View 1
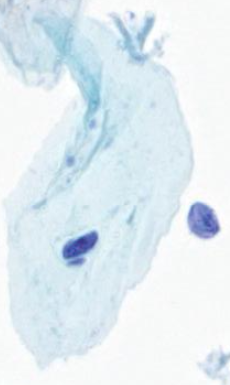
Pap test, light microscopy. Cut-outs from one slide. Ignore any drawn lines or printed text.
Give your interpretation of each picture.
Read as superficial squamous cell(s).
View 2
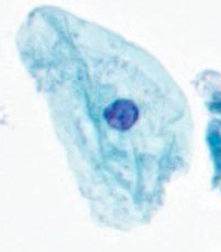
Intermediate squamous cell(s). Category: normal cellular component.
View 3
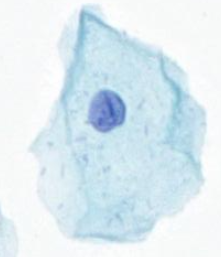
Read as intermediate squamous cell(s).
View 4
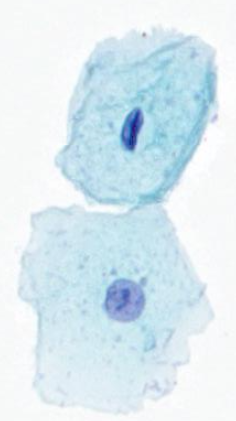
Intermediate squamous cell(s). Category: normal cellular component.
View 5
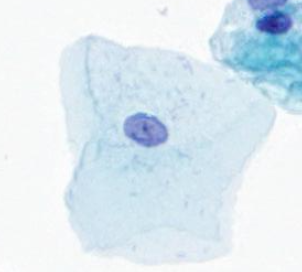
Interpretation: intermediate squamous cell(s).
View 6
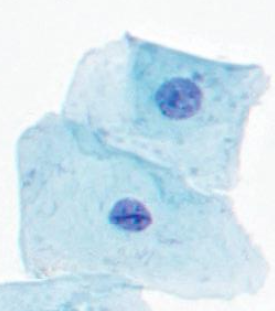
Read as intermediate squamous cell(s).
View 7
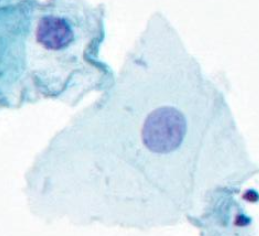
The finding here is intermediate squamous cell(s).
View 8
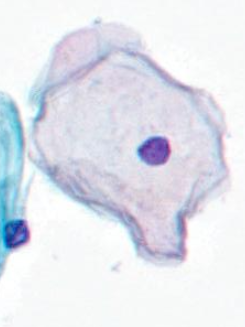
Seen here: intermediate squamous cell(s) (category: normal cellular component).